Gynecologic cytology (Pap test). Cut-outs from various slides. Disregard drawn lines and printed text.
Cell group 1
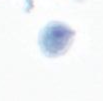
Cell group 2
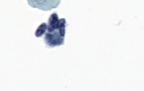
Cell group 1: Trichomonas vaginalis
Cell group 2: atypical endocervical cells, favor neoplastic